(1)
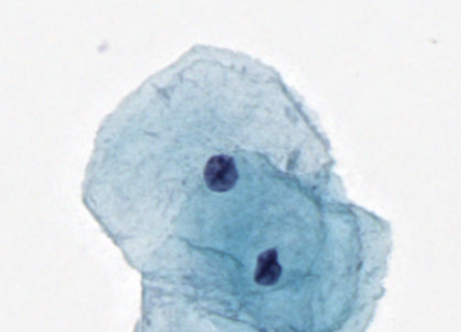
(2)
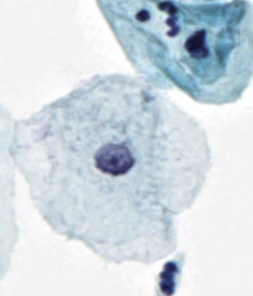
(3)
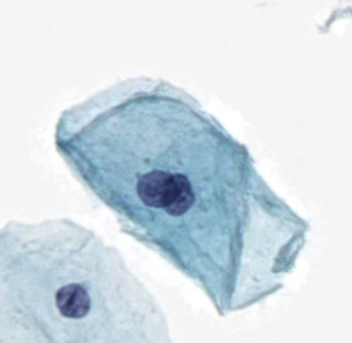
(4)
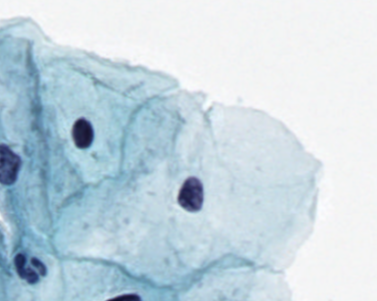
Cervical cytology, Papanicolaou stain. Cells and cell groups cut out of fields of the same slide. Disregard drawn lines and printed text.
Image 1: intermediate squamous cell(s)
Image 2: intermediate squamous cell(s)
Image 3: intermediate squamous cell(s)
Image 4: superficial squamous cell(s)